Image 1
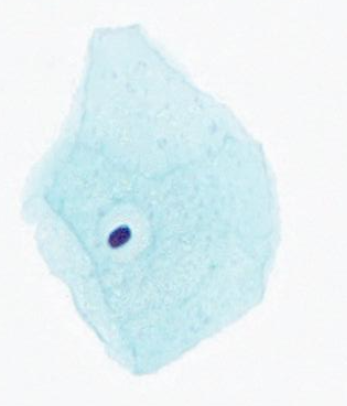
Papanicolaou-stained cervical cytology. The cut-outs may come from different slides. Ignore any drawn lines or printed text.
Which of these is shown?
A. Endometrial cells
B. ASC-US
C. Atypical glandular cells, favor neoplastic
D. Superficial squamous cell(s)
D. Superficial squamous cell(s)
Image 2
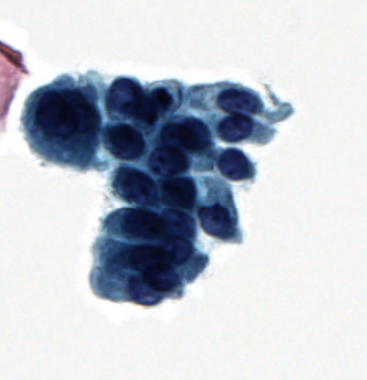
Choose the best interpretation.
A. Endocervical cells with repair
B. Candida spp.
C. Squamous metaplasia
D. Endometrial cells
D. Endometrial cells
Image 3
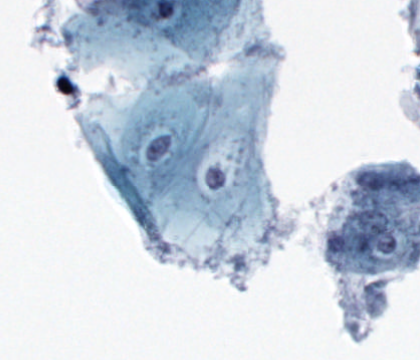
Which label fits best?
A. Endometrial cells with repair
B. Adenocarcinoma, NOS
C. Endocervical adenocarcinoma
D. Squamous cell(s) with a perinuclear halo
D. Squamous cell(s) with a perinuclear halo